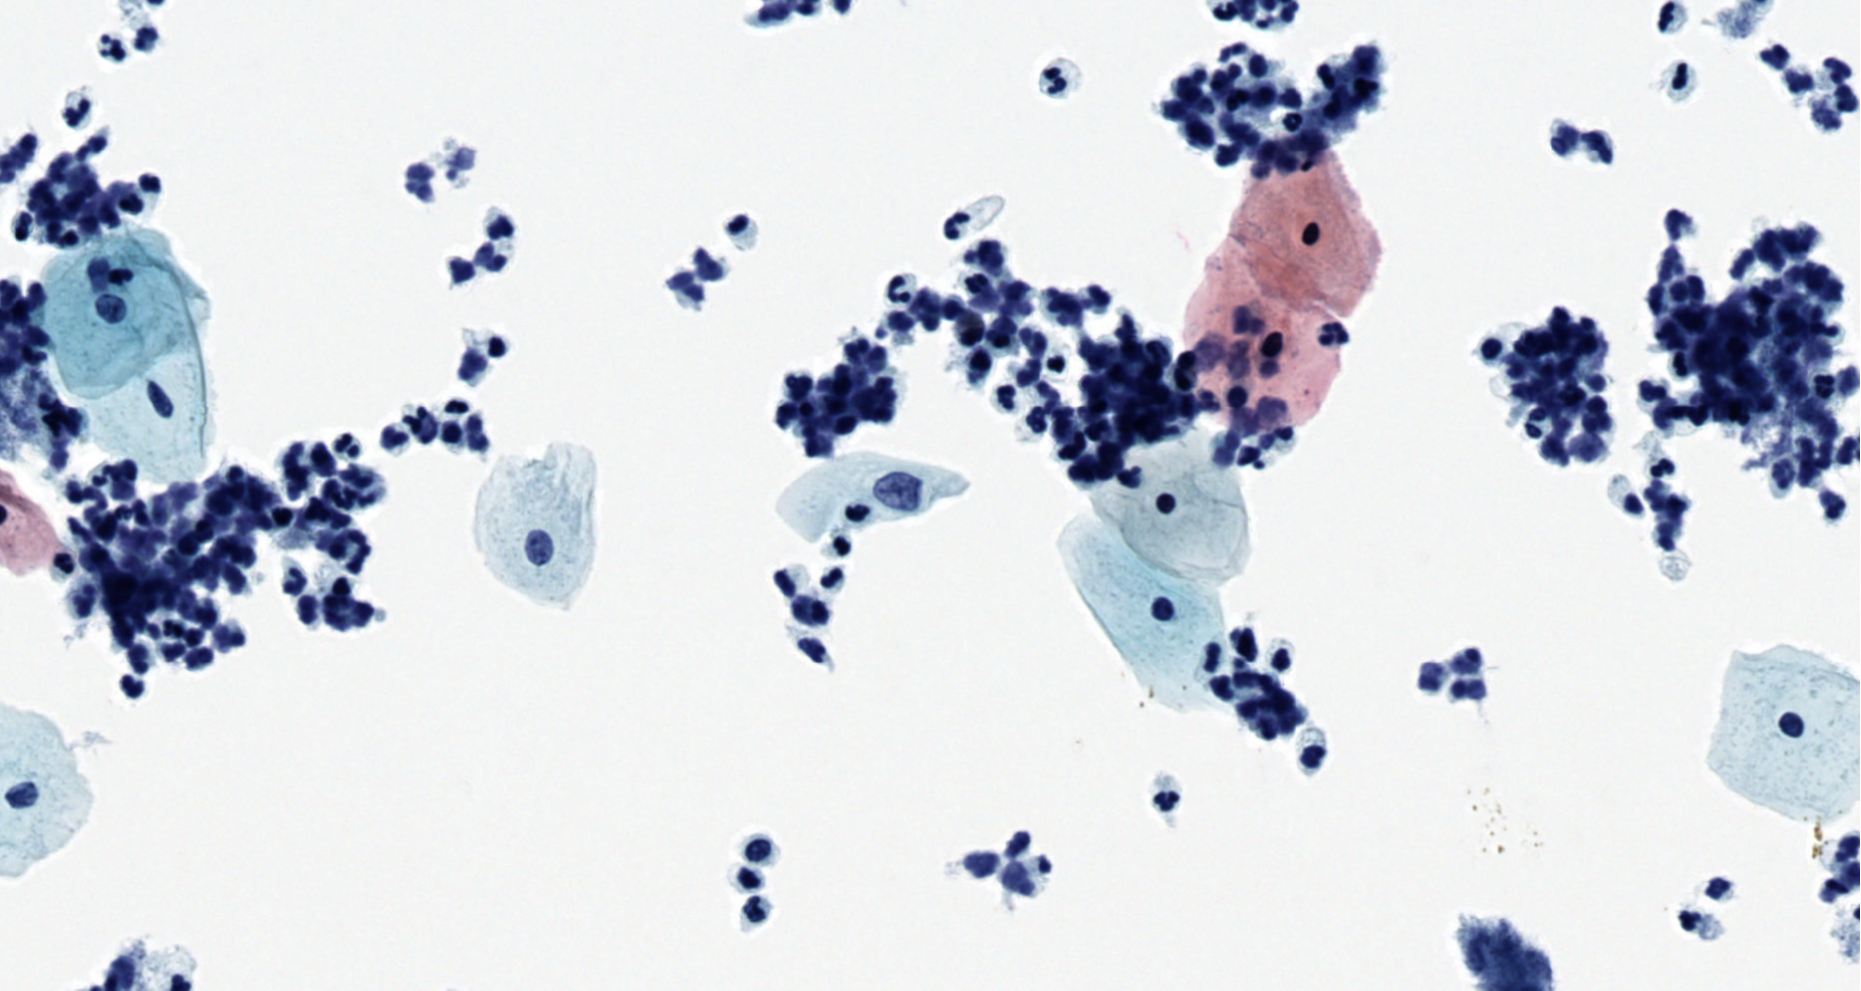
Gynecologic cytology (Pap test).
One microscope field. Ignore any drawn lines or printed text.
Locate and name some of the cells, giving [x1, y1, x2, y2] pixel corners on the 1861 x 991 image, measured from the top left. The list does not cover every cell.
1. Intermediate squamous cell(s): [0, 206, 254, 492]
2. Intermediate squamous cell(s): [0, 687, 131, 925]
3. Intermediate squamous cell(s): [450, 413, 656, 654]
4. Intermediate squamous cell(s): [737, 413, 980, 606]
5. Superficial squamous cell(s): [1050, 94, 1380, 731]